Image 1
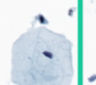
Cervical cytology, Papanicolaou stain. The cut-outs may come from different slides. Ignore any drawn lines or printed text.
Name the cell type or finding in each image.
Superficial squamous cell(s). Category: normal cellular component.
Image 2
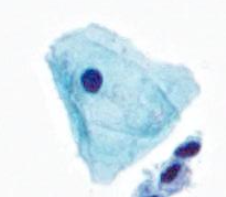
The finding here is superficial squamous cell(s).
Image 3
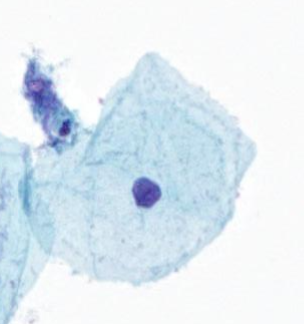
Intermediate squamous cell(s).
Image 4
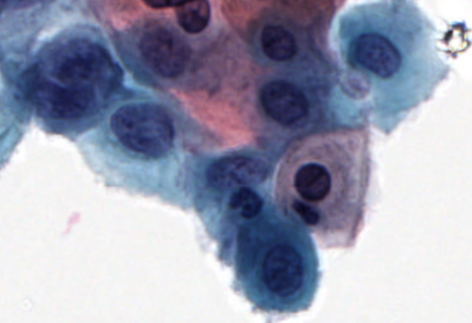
Atypical squamous cells, cannot exclude HSIL (ASC-H).